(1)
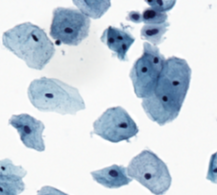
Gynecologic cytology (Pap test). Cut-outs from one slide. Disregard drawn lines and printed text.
{"finding": "intermediate squamous cell(s)", "category": "normal cellular component"}
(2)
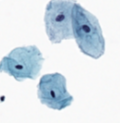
{"finding": "intermediate squamous cell(s)", "category": "normal cellular component"}
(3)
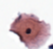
{"finding": "superficial squamous cell(s)", "category": "normal cellular component"}